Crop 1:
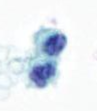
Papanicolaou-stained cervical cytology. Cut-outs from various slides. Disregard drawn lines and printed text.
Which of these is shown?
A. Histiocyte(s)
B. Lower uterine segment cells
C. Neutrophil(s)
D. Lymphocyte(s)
C. Neutrophil(s)
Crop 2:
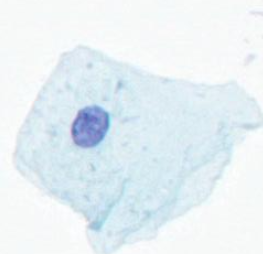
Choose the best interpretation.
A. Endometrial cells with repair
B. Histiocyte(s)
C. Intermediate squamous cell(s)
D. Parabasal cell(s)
C. Intermediate squamous cell(s)
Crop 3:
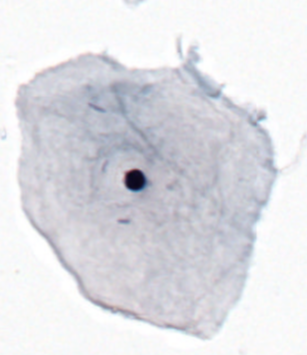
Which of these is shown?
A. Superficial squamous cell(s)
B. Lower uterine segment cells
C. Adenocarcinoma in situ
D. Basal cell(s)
A. Superficial squamous cell(s)